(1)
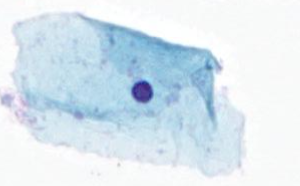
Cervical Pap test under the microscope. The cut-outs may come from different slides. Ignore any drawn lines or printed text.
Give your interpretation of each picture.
Superficial squamous cell(s). Category: normal cellular component.
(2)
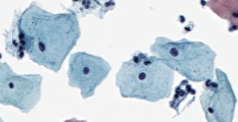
Interpretation: intermediate squamous cell(s).
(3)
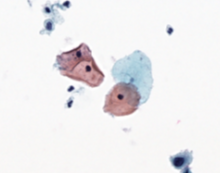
Interpretation: keratotic change.
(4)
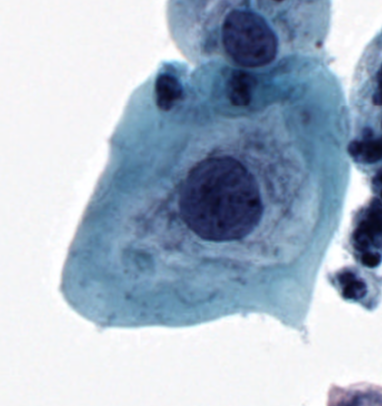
Interpretation: atypical squamous cells of undetermined significance (ASC-US).